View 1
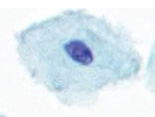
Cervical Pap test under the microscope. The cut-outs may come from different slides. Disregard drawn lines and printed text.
Seen here: intermediate squamous cell(s) (category: normal cellular component).
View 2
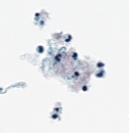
Polymorphonuclear neutrophil(s).
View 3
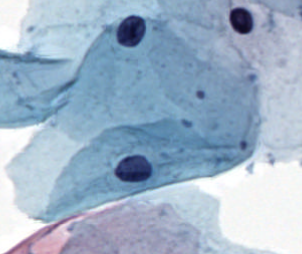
Interpretation: intermediate squamous cell(s).
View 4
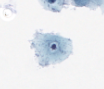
The finding here is squamous cell(s) with a perinuclear halo.